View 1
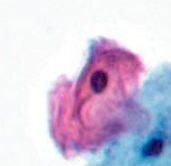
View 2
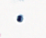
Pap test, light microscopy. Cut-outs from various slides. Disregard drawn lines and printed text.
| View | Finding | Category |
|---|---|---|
| 1 | superficial squamous cell(s) | normal cellular component |
| 2 | neutrophil(s) | - |